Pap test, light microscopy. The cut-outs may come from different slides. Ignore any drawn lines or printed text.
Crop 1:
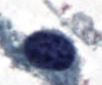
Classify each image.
Atypical glandular cells, not otherwise specified (AGC-NOS).
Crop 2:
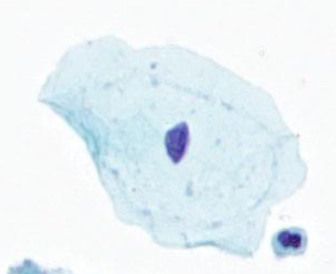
Superficial squamous cell(s).
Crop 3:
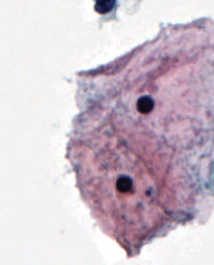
The finding here is superficial squamous cell(s).
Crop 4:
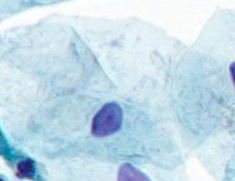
Seen here: intermediate squamous cell(s) (category: normal cellular component).
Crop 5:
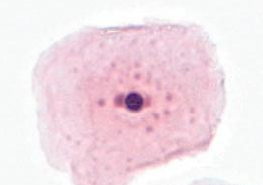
Read as superficial squamous cell(s).
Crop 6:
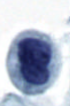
Seen here: ASC-H (category: epithelial cell abnormality, squamous).
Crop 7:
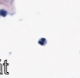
Polymorphonuclear neutrophil(s).
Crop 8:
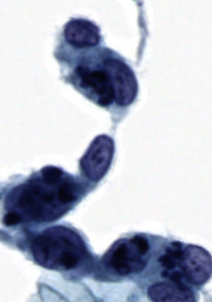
Seen here: HSIL (category: epithelial cell abnormality, squamous).